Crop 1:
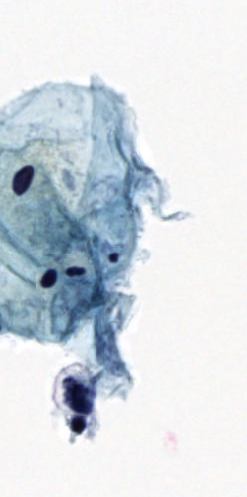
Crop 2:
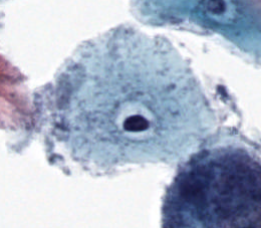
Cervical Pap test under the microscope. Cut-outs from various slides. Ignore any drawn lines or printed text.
Crop 1: intermediate squamous cell(s)
Crop 2: squamous cell(s) with a perinuclear halo